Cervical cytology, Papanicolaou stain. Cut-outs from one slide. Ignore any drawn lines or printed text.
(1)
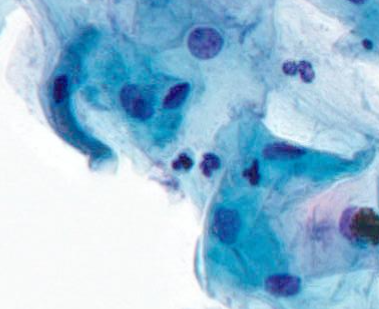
Interpretation: intermediate squamous cell(s).
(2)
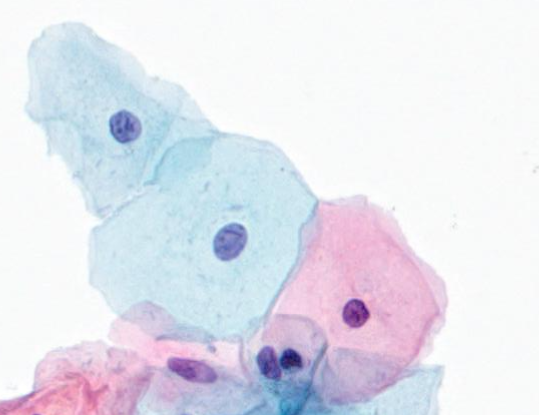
Seen here: intermediate squamous cell(s) (category: normal cellular component).